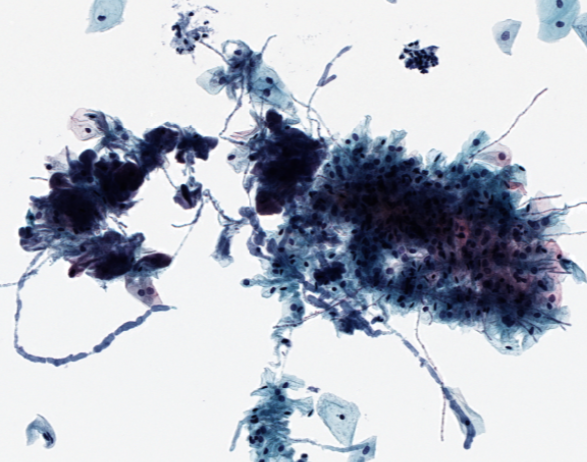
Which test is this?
Cervical Pap test under the microscope.
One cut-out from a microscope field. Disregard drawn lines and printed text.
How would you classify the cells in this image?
Seen here: Candida spp. (category: organism).